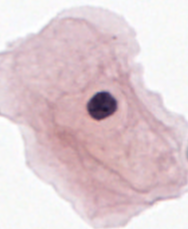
Cervical cytology, Papanicolaou stain.
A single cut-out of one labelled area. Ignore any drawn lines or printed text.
Interpretation: superficial squamous cell(s).